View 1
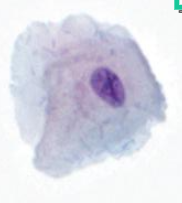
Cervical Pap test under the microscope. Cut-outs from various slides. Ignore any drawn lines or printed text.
Finding: keratotic change
Category: non-neoplastic finding
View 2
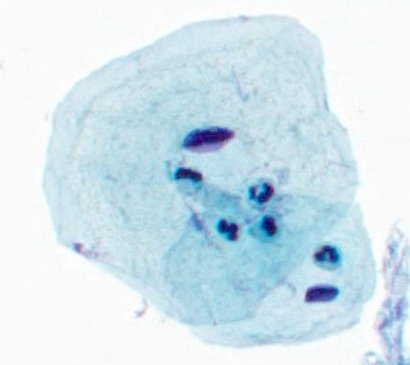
Finding: intermediate squamous cell(s)
Category: normal cellular component
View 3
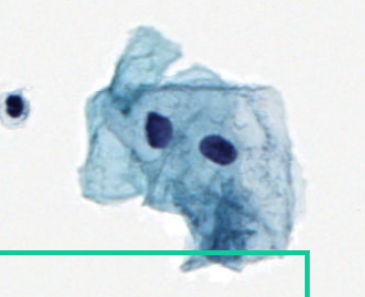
Finding: intermediate squamous cell(s)
Category: normal cellular component
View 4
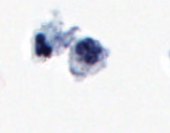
Finding: neutrophil(s)
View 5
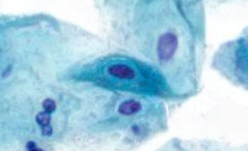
Finding: squamous metaplasia
Category: non-neoplastic finding
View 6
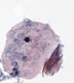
Finding: superficial squamous cell(s)
Category: normal cellular component
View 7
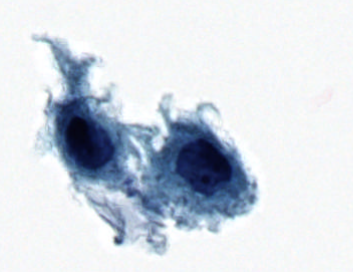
Finding: atypical squamous cells of undetermined significance (ASC-US)
Category: epithelial cell abnormality, squamous
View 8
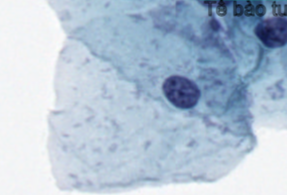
Finding: intermediate squamous cell(s)
Category: normal cellular component